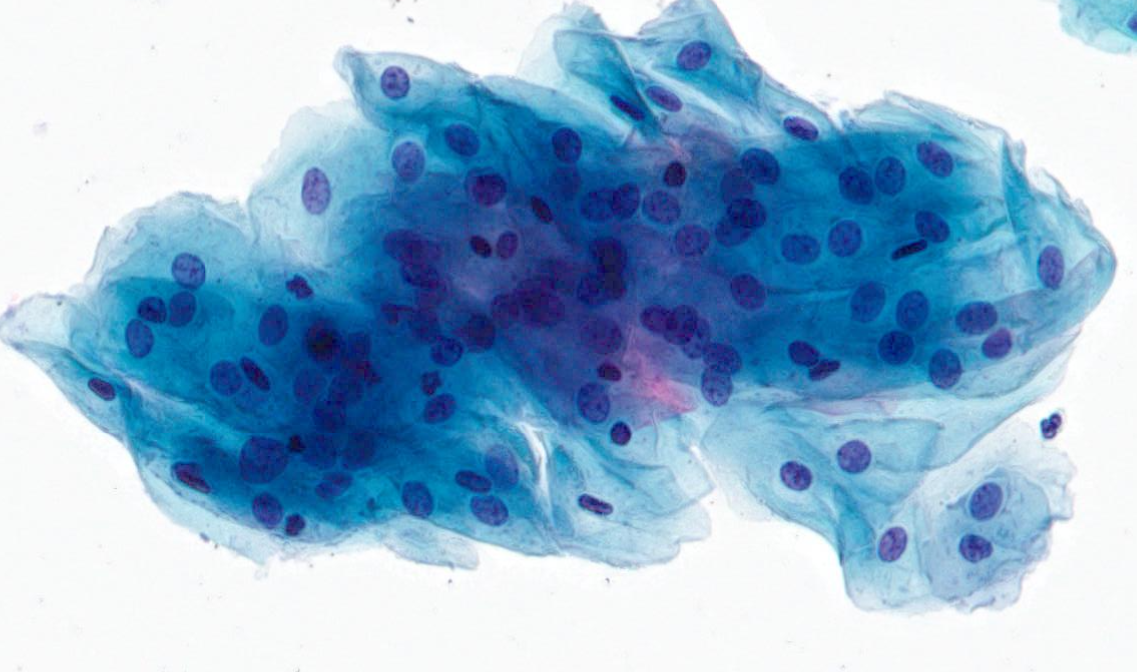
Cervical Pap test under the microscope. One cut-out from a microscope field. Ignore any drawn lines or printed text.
Intermediate squamous cell(s). Category: normal cellular component.